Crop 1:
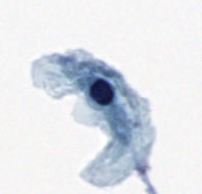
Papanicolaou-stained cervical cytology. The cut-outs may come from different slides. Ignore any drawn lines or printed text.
Read as intermediate squamous cell(s).
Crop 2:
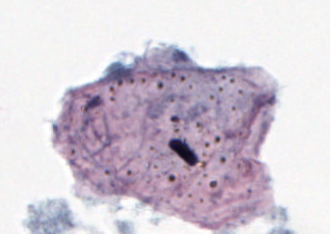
Superficial squamous cell(s).
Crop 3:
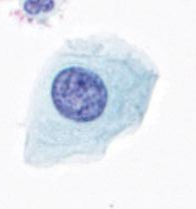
Low-grade squamous intraepithelial lesion (LSIL). Category: epithelial cell abnormality, squamous.
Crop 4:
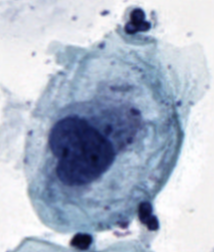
ASC-US.